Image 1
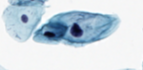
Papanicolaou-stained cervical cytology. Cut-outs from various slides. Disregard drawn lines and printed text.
Read as ASC-US.
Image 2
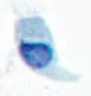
This shows tubal metaplasia.
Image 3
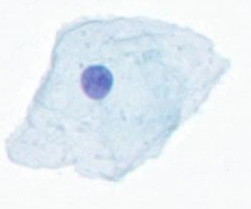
Seen here: intermediate squamous cell(s) (category: normal cellular component).
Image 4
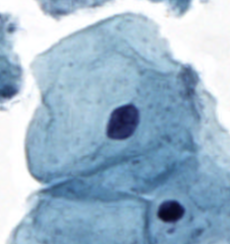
The finding here is intermediate squamous cell(s).
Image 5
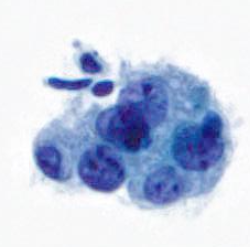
Seen here: endocervical glandular cell(s) (category: normal cellular component).
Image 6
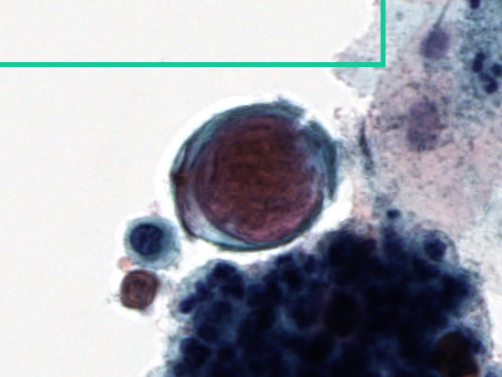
The finding here is squamous cell carcinoma.